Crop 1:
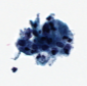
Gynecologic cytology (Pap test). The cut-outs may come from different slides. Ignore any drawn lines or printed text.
Interpretation: polymorphonuclear neutrophil(s).
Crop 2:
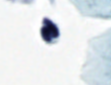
Interpretation: polymorphonuclear neutrophil(s).
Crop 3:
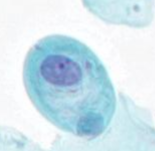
Interpretation: squamous metaplasia.
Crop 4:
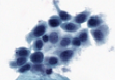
Interpretation: endocervical cell(s).